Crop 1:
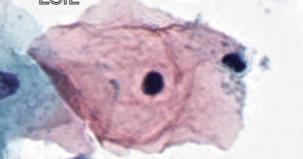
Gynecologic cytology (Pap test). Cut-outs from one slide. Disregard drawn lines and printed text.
The finding here is superficial squamous cell(s).
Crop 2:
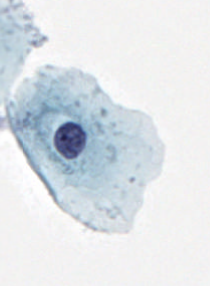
Intermediate squamous cell(s). Category: normal cellular component.
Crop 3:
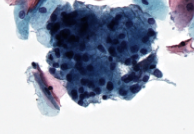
Seen here: endocervical cell(s) (category: normal cellular component).
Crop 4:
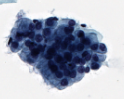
The finding here is endocervical cell(s).
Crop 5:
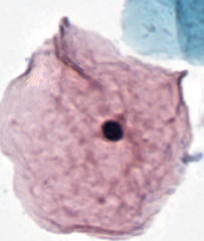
Interpretation: superficial squamous cell(s).